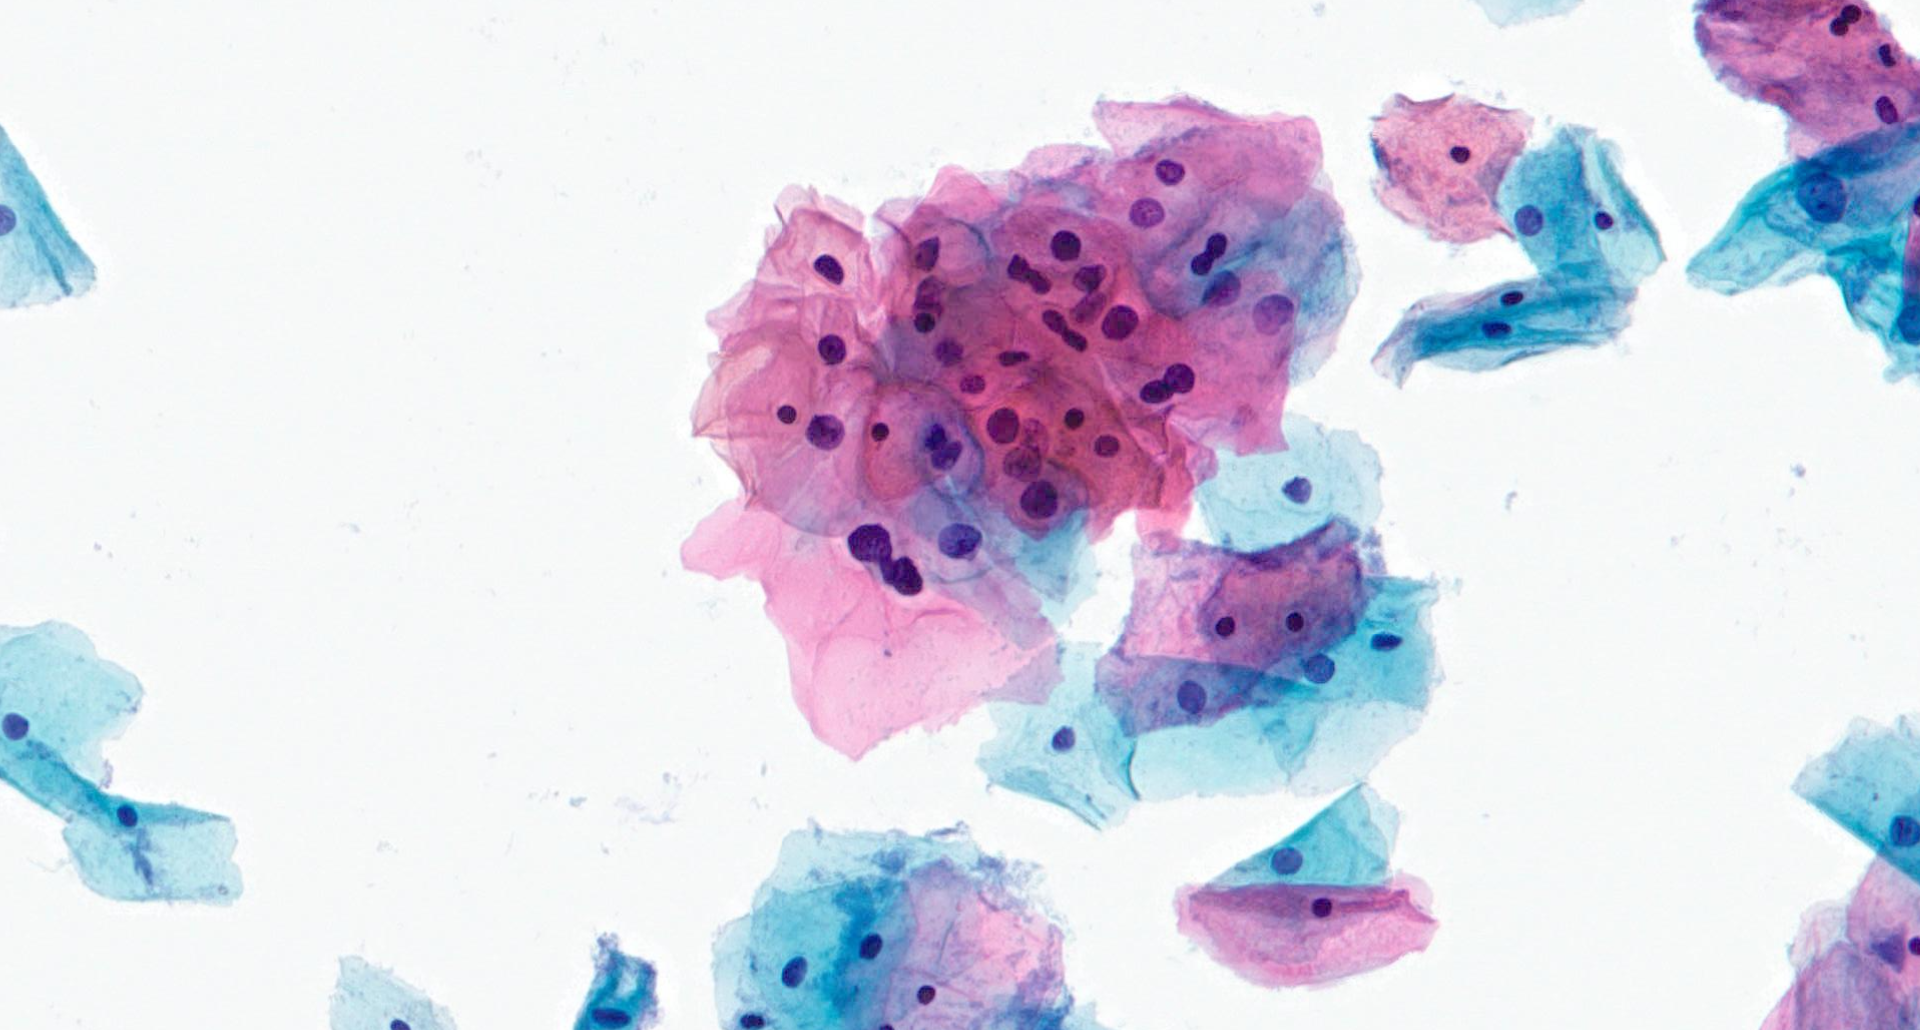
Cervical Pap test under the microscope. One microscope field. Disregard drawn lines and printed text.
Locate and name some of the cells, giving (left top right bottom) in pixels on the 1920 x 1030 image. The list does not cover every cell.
ASC-US at (616 56 1696 837)
Superficial squamous cell(s) at (1155 778 1448 1006)